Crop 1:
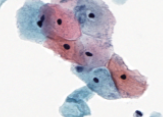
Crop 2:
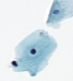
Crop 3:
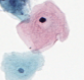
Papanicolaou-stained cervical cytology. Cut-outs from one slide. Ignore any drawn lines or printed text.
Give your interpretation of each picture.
Crop 1: superficial squamous cell(s)
Crop 2: superficial squamous cell(s)
Crop 3: superficial squamous cell(s)